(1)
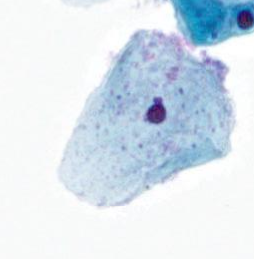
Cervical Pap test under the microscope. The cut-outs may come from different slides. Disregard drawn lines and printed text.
Read as superficial squamous cell(s).
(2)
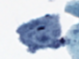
The finding here is shift in flora suggestive of bacterial vaginosis.
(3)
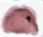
Read as superficial squamous cell(s).
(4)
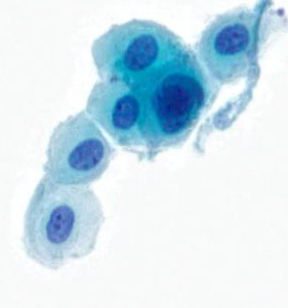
Read as squamous metaplasia.
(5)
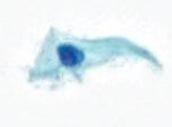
Seen here: squamous metaplasia (category: non-neoplastic finding).
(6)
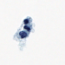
Read as neutrophil(s).